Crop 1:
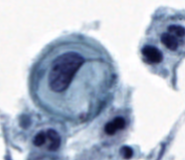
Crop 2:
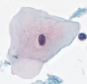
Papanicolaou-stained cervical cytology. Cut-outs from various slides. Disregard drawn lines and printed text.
Crop 1: parabasal cell(s)
Crop 2: superficial squamous cell(s)